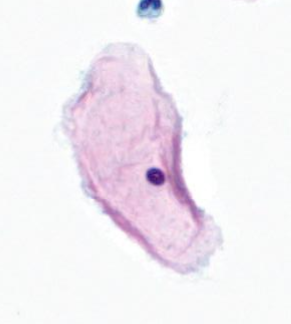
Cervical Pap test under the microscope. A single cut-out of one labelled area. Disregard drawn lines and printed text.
Interpretation: superficial squamous cell(s).